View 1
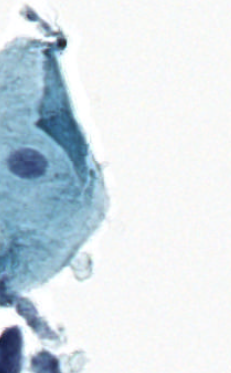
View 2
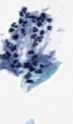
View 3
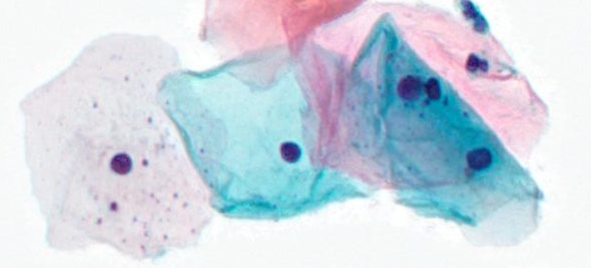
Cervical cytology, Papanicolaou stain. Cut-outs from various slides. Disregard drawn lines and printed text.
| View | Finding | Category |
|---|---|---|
| 1 | intermediate squamous cell(s) | normal cellular component |
| 2 | polymorphonuclear neutrophil(s) | - |
| 3 | superficial squamous cell(s) | normal cellular component |